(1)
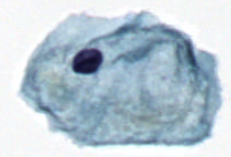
Gynecologic cytology (Pap test).
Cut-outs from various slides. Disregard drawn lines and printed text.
{"finding": "superficial squamous cell(s)", "category": "normal cellular component"}
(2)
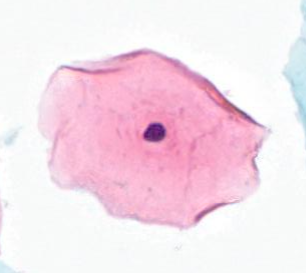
{"finding": "superficial squamous cell(s)", "category": "normal cellular component"}
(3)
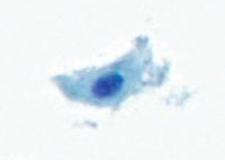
{"finding": "parabasal cell(s)", "category": "normal cellular component"}